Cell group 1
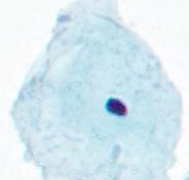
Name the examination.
Papanicolaou-stained cervical cytology.
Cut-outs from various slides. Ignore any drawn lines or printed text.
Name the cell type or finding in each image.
Superficial squamous cell(s). Category: normal cellular component.
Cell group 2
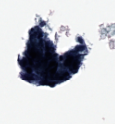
The finding here is high-grade squamous intraepithelial lesion (HSIL).
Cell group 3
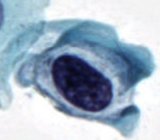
Low-grade squamous intraepithelial lesion (LSIL). Category: epithelial cell abnormality, squamous.
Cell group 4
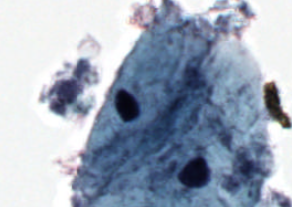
Intermediate squamous cell(s). Category: normal cellular component.
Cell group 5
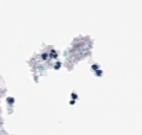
This shows polymorphonuclear neutrophil(s).